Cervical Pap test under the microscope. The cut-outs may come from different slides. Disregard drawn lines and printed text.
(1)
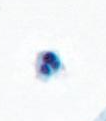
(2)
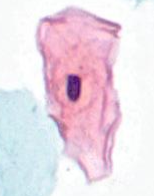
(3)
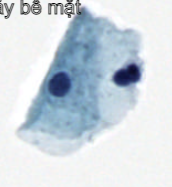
Image 1: polymorphonuclear neutrophil(s)
Image 2: superficial squamous cell(s)
Image 3: intermediate squamous cell(s)